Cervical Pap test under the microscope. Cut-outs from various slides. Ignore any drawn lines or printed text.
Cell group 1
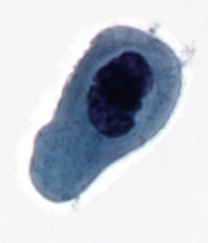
ASC-H.
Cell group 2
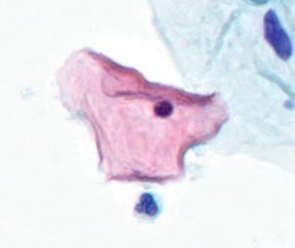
Seen here: superficial squamous cell(s) (category: normal cellular component).
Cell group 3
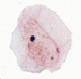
Read as superficial squamous cell(s).